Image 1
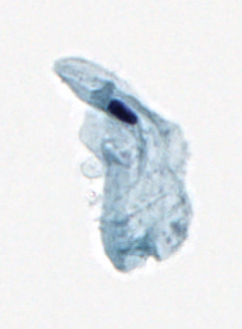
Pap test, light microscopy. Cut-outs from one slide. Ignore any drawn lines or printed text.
Finding: superficial squamous cell(s)
Category: normal cellular component
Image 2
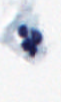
Finding: polymorphonuclear neutrophil(s)
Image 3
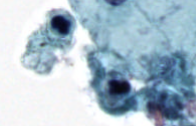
Finding: polymorphonuclear neutrophil(s)
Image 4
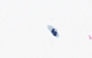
Finding: polymorphonuclear neutrophil(s)
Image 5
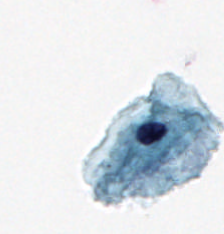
Finding: intermediate squamous cell(s)
Category: normal cellular component
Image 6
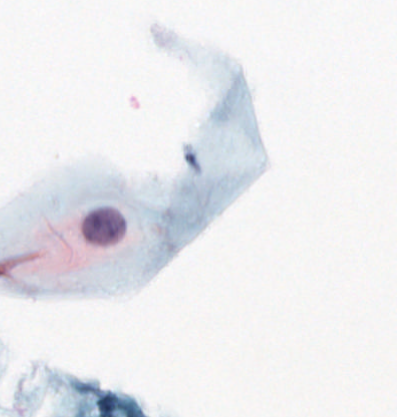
Finding: intermediate squamous cell(s)
Category: normal cellular component